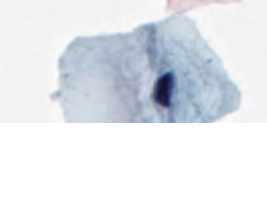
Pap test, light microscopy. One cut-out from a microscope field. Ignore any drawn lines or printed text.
Interpretation: intermediate squamous cell(s).